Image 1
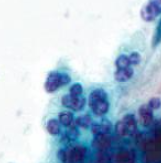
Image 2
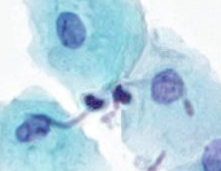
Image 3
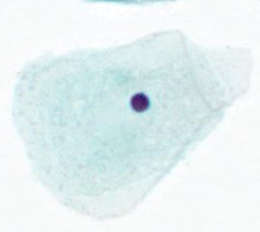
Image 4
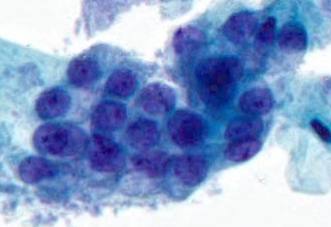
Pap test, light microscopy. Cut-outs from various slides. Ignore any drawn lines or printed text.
Image 1: neutrophil(s)
Image 2: fungal organisms morphologically consistent with Candida spp.
Image 3: superficial squamous cell(s)
Image 4: endocervical cell(s)